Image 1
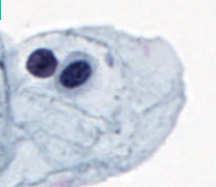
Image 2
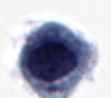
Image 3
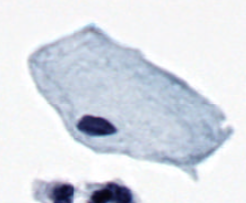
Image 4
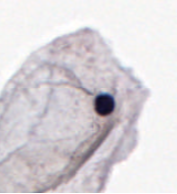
Gynecologic cytology (Pap test).
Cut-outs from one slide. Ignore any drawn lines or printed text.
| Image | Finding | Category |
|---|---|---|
| 1 | intermediate squamous cell(s) | normal cellular component |
| 2 | atypical squamous cells, cannot exclude HSIL (ASC-H) | epithelial cell abnormality, squamous |
| 3 | intermediate squamous cell(s) | normal cellular component |
| 4 | superficial squamous cell(s) | normal cellular component |